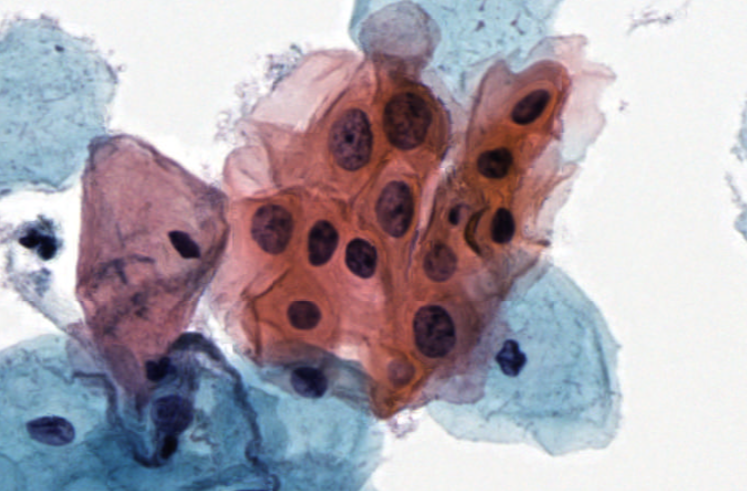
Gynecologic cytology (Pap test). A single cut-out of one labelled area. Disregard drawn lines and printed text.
Finding: low-grade squamous intraepithelial lesion (LSIL)
Category: epithelial cell abnormality, squamous